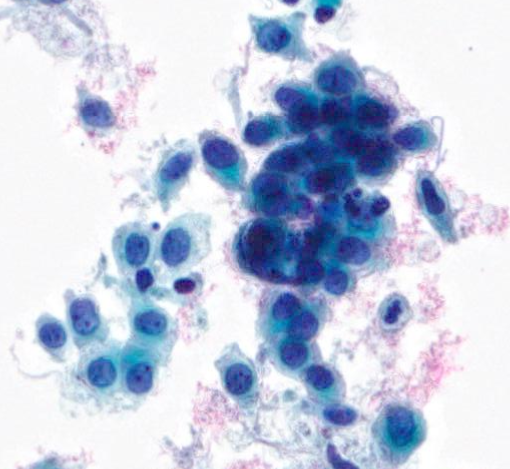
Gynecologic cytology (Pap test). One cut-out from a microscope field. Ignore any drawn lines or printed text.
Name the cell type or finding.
High-grade squamous intraepithelial lesion (HSIL). Category: epithelial cell abnormality, squamous.